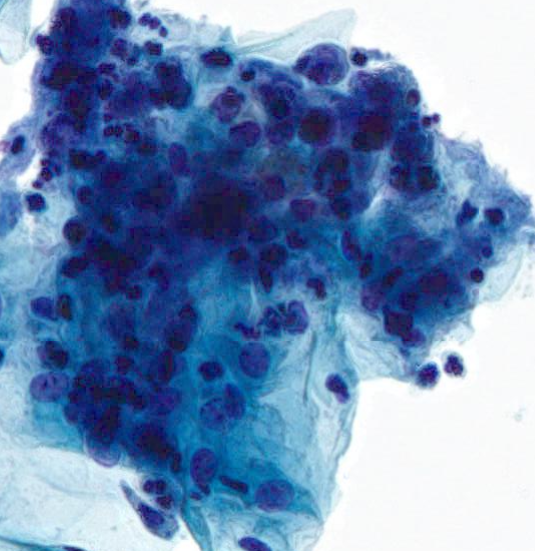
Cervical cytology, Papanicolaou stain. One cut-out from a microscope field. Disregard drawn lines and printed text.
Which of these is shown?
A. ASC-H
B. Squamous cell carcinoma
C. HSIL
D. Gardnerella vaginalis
C. HSIL